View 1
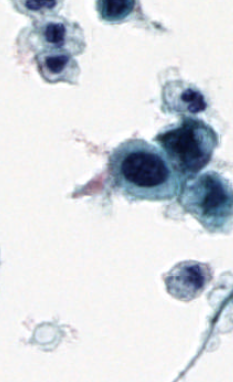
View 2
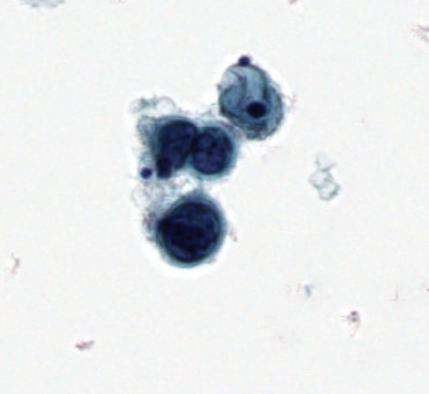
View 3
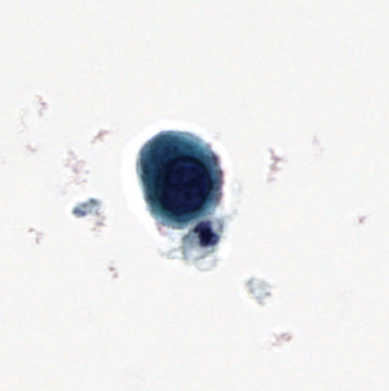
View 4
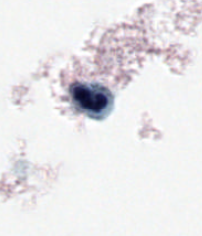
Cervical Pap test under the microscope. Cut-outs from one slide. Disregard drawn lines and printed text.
View 1: HSIL
View 2: HSIL
View 3: atypical squamous cells, cannot exclude HSIL (ASC-H)
View 4: polymorphonuclear neutrophil(s)